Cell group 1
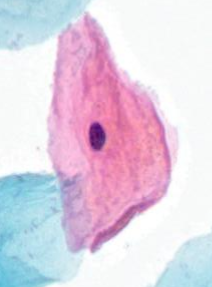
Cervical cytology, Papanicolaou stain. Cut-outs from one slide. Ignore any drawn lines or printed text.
{"finding": "superficial squamous cell(s)", "category": "normal cellular component"}
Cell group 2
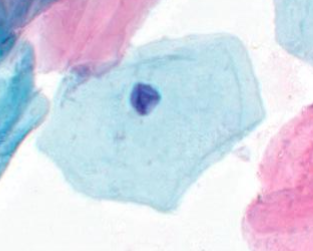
{"finding": "intermediate squamous cell(s)", "category": "normal cellular component"}
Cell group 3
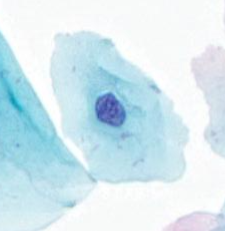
{"finding": "intermediate squamous cell(s)", "category": "normal cellular component"}
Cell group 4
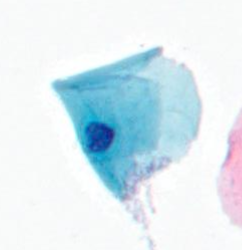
{"finding": "intermediate squamous cell(s)", "category": "normal cellular component"}
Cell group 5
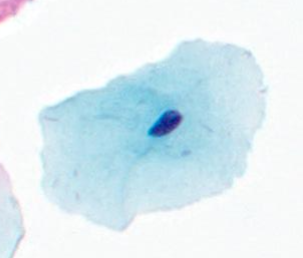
{"finding": "superficial squamous cell(s)", "category": "normal cellular component"}
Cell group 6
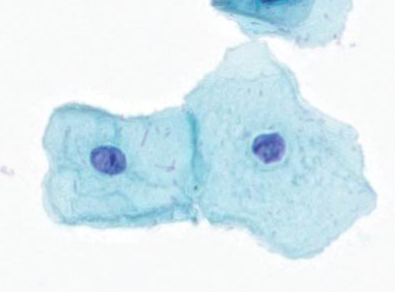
{"finding": "intermediate squamous cell(s)", "category": "normal cellular component"}